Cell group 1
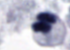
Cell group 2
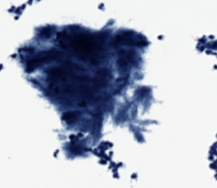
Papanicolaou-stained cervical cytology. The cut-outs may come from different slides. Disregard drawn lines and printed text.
Cell group 1: neutrophil(s)
Cell group 2: Actinomyces spp.